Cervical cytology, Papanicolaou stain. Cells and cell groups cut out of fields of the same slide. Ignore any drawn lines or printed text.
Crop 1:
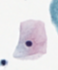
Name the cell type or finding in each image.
Seen here: superficial squamous cell(s) (category: normal cellular component).
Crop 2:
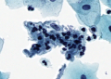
Read as neutrophil(s).
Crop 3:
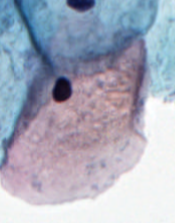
Interpretation: superficial squamous cell(s).
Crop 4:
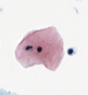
Seen here: superficial squamous cell(s) (category: normal cellular component).
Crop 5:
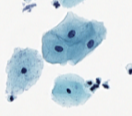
Read as intermediate squamous cell(s).
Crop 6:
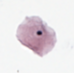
This shows superficial squamous cell(s).
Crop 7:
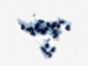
Neutrophil(s).
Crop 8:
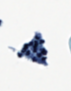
This shows neutrophil(s).